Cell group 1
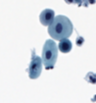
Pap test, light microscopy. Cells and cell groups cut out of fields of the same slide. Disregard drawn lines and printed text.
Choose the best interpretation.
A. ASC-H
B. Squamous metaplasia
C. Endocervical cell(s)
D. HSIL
B. Squamous metaplasia
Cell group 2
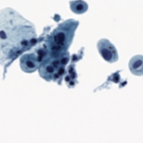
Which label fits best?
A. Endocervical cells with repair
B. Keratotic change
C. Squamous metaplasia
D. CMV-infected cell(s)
C. Squamous metaplasia
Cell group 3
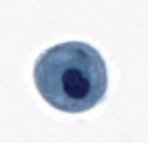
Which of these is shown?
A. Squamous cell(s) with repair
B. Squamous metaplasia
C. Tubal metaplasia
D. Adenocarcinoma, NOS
B. Squamous metaplasia